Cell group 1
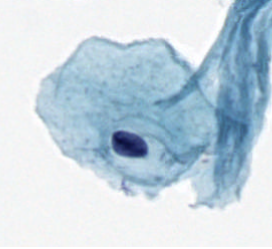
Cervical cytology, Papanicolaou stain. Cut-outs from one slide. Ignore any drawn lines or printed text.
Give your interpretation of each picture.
Intermediate squamous cell(s).
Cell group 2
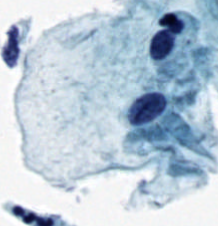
Seen here: intermediate squamous cell(s) (category: normal cellular component).
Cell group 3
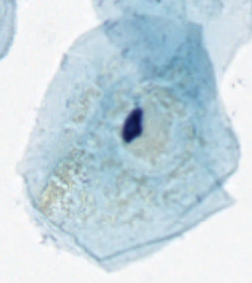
Interpretation: superficial squamous cell(s).